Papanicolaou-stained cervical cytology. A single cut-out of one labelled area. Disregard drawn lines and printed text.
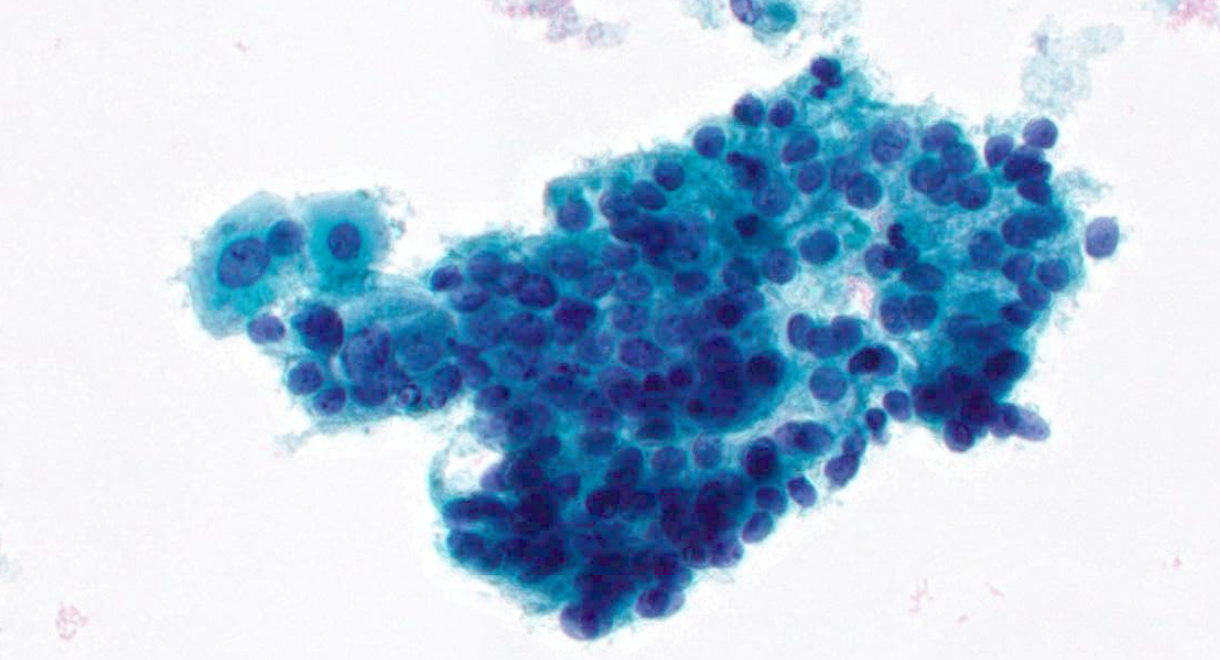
Finding: endocervical cell(s)
Category: normal cellular component